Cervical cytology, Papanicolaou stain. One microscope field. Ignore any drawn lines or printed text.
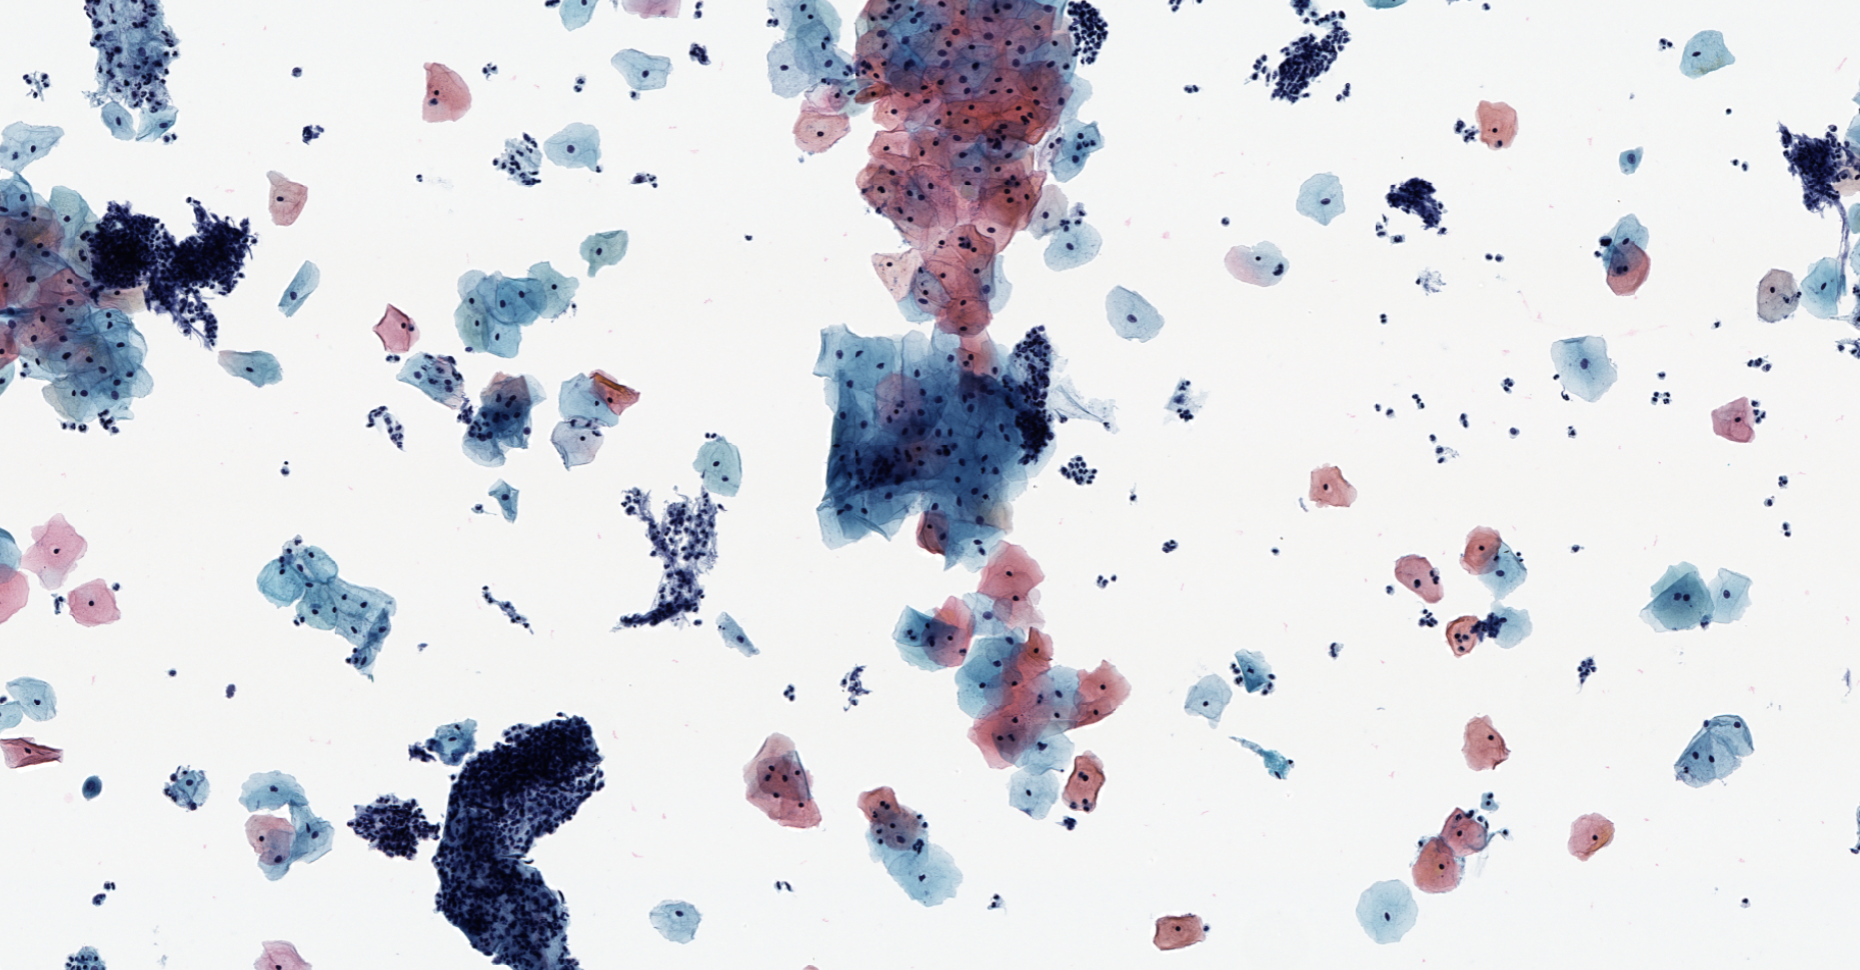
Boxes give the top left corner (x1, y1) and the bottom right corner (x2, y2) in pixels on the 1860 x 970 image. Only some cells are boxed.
Intermediate squamous cell(s) at x1=798, y1=309, x2=1066, y2=558